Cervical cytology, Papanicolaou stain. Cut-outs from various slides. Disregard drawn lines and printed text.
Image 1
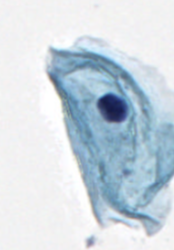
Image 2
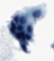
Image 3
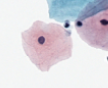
Image 1: intermediate squamous cell(s)
Image 2: squamous metaplasia
Image 3: superficial squamous cell(s)